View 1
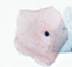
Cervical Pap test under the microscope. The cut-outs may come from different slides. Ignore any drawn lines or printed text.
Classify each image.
The finding here is superficial squamous cell(s).
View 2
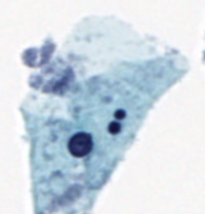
The finding here is superficial squamous cell(s).
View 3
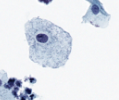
This shows intermediate squamous cell(s).
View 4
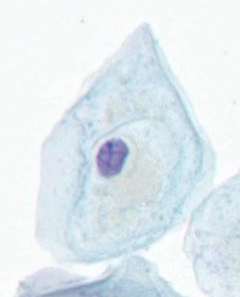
Interpretation: intermediate squamous cell(s).
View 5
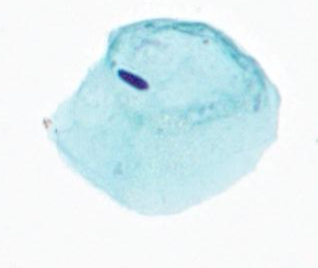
Interpretation: superficial squamous cell(s).